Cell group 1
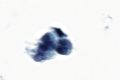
Cervical Pap test under the microscope.
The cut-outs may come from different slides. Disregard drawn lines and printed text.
Atypical endocervical cells, favor neoplastic.
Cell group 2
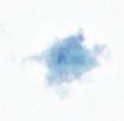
Seen here: Trichomonas vaginalis (category: organism).